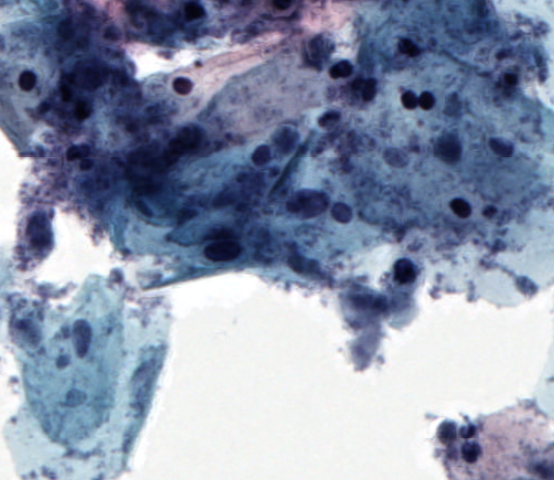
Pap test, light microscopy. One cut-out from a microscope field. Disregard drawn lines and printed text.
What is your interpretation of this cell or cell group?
Interpretation: Gardnerella vaginalis (shift in flora suggestive of bacterial vaginosis).